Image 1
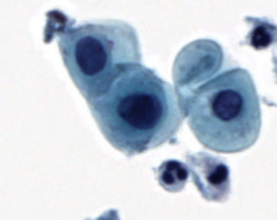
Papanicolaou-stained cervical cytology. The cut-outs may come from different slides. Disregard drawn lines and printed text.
Finding: squamous metaplasia
Category: non-neoplastic finding
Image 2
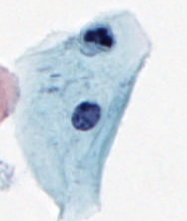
Finding: intermediate squamous cell(s)
Category: normal cellular component